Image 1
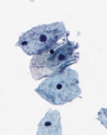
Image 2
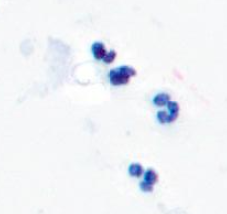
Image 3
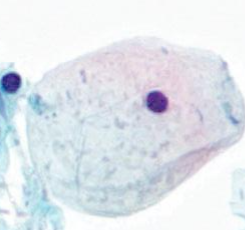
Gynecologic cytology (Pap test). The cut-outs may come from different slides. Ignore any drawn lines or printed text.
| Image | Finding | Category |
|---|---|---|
| 1 | Gardnerella vaginalis | organism |
| 2 | neutrophil(s) | - |
| 3 | superficial squamous cell(s) | normal cellular component |